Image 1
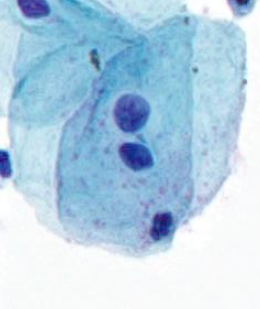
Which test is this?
Papanicolaou-stained cervical cytology.
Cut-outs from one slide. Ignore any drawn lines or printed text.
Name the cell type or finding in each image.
This shows intermediate squamous cell(s).
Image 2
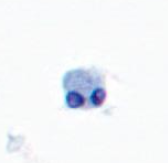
The finding here is polymorphonuclear neutrophil(s).
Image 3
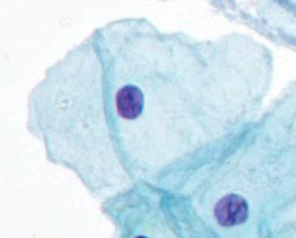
Intermediate squamous cell(s).
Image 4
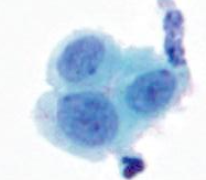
Squamous metaplasia.
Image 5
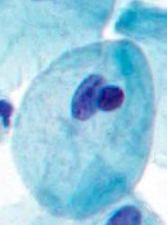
Interpretation: intermediate squamous cell(s).